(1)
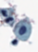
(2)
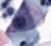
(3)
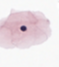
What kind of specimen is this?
Cervical cytology, Papanicolaou stain.
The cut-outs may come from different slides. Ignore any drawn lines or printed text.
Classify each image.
Image 1: parabasal cell(s)
Image 2: atypical squamous cells of undetermined significance (ASC-US)
Image 3: superficial squamous cell(s)